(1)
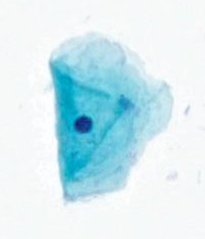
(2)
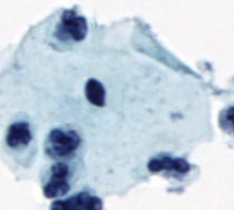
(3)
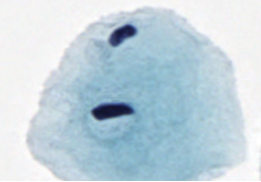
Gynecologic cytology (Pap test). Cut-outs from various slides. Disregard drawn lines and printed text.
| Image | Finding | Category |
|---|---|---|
| 1 | superficial squamous cell(s) | normal cellular component |
| 2 | superficial squamous cell(s) | normal cellular component |
| 3 | superficial squamous cell(s) | normal cellular component |